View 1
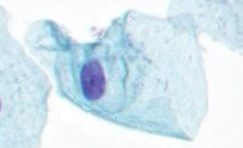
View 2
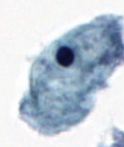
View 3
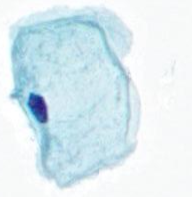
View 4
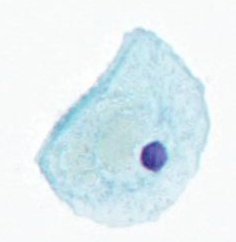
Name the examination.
Cervical cytology, Papanicolaou stain.
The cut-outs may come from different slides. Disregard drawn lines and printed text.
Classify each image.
View 1: intermediate squamous cell(s)
View 2: superficial squamous cell(s)
View 3: superficial squamous cell(s)
View 4: intermediate squamous cell(s)